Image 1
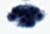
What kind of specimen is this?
Cervical cytology, Papanicolaou stain.
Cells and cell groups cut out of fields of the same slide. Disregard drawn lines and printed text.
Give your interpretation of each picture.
This shows histiocyte(s).
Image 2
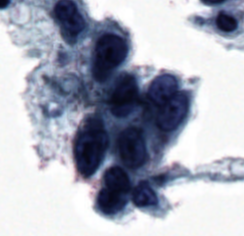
Endometrial cells with repair. Category: non-neoplastic finding.